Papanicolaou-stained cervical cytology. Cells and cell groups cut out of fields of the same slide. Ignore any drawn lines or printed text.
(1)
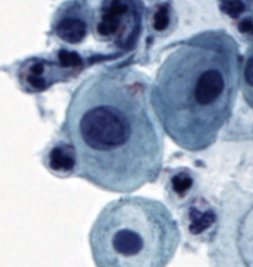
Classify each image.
The finding here is squamous metaplasia.
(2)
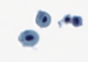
This shows squamous metaplasia.
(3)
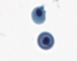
Read as squamous metaplasia.
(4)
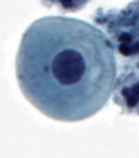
This shows squamous metaplasia.
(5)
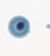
The finding here is parabasal cell(s).
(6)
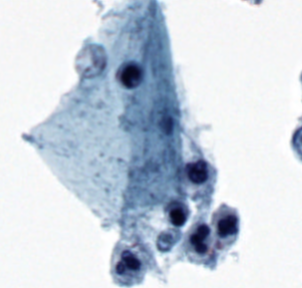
Seen here: superficial squamous cell(s) (category: normal cellular component).
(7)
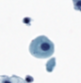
Seen here: squamous metaplasia (category: non-neoplastic finding).
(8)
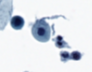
Squamous metaplasia.